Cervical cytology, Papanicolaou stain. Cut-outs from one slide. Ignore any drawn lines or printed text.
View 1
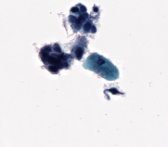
Finding: ASC-H
Category: epithelial cell abnormality, squamous
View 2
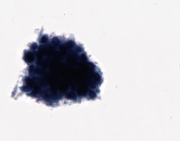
Finding: ASC-H
Category: epithelial cell abnormality, squamous
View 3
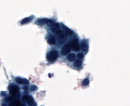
Finding: squamous cell carcinoma (SCC)
Category: epithelial cell abnormality, squamous
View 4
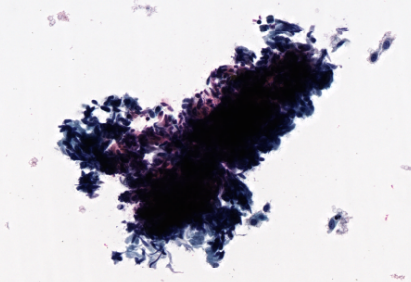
Finding: HSIL
Category: epithelial cell abnormality, squamous
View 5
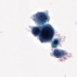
Finding: HSIL
Category: epithelial cell abnormality, squamous